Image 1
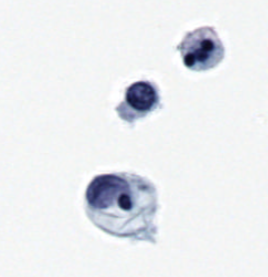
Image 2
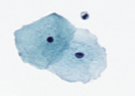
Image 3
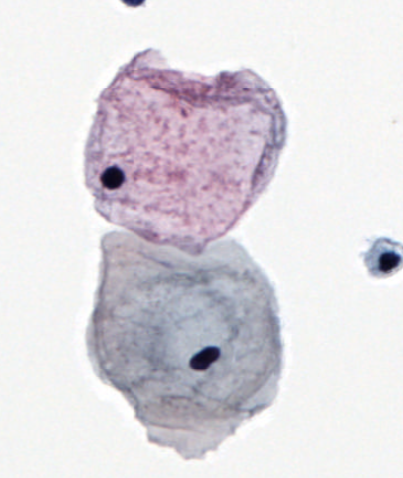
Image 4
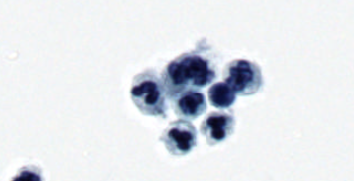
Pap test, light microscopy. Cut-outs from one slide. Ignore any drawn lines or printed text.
Image 1: polymorphonuclear neutrophil(s)
Image 2: superficial squamous cell(s)
Image 3: superficial squamous cell(s)
Image 4: polymorphonuclear neutrophil(s)